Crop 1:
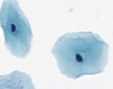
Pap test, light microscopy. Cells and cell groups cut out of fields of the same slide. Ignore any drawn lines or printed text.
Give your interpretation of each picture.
Intermediate squamous cell(s). Category: normal cellular component.
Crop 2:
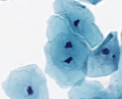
Read as intermediate squamous cell(s).
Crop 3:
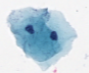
Read as intermediate squamous cell(s).
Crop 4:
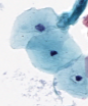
Intermediate squamous cell(s). Category: normal cellular component.